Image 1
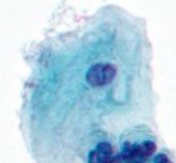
Cervical Pap test under the microscope.
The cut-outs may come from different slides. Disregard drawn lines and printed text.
Finding: intermediate squamous cell(s)
Category: normal cellular component
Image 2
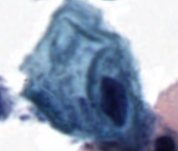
Finding: superficial squamous cell(s)
Category: normal cellular component